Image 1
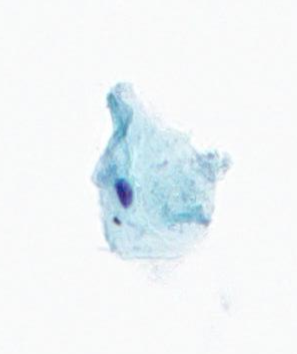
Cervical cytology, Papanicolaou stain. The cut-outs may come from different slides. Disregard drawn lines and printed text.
{"finding": "superficial squamous cell(s)", "category": "normal cellular component"}
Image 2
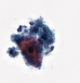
{"finding": "Gardnerella vaginalis", "category": "organism"}
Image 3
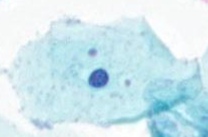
{"finding": "intermediate squamous cell(s)", "category": "normal cellular component"}
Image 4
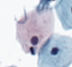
{"finding": "superficial squamous cell(s)", "category": "normal cellular component"}
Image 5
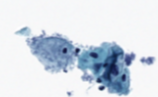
{"finding": "Gardnerella vaginalis", "category": "organism"}